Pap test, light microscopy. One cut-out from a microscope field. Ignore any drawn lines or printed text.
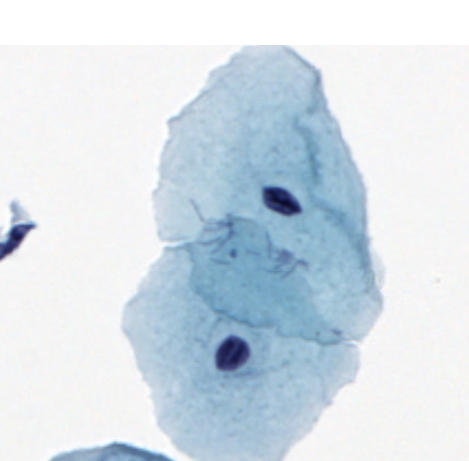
Intermediate squamous cell(s). Category: normal cellular component.